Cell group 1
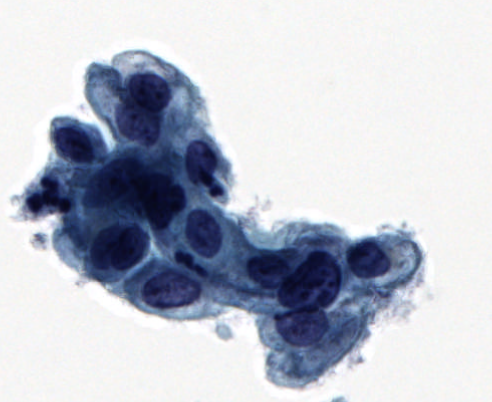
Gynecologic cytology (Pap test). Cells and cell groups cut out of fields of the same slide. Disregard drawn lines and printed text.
Interpretation: high-grade squamous intraepithelial lesion (HSIL).
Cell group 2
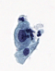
Read as low-grade squamous intraepithelial lesion (LSIL).
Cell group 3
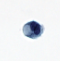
The finding here is atypical squamous cells, cannot exclude HSIL (ASC-H).
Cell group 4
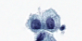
Seen here: low-grade squamous intraepithelial lesion (LSIL) (category: epithelial cell abnormality, squamous).
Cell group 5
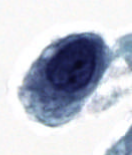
This shows high-grade squamous intraepithelial lesion (HSIL).